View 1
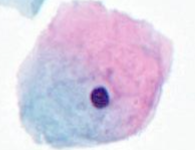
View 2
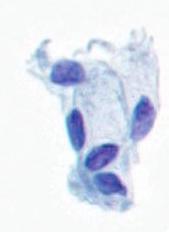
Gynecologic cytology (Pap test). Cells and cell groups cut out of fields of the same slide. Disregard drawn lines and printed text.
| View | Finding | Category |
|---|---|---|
| 1 | superficial squamous cell(s) | normal cellular component |
| 2 | endocervical glandular cell(s) | normal cellular component |